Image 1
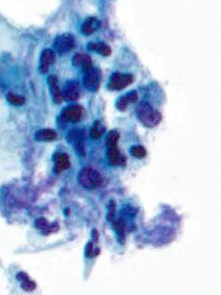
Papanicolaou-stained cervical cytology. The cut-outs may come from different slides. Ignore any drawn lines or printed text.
Finding: polymorphonuclear neutrophil(s)
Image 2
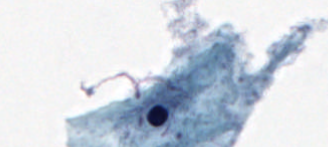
Finding: intermediate squamous cell(s)
Category: normal cellular component
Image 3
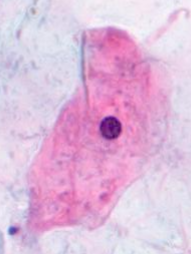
Finding: superficial squamous cell(s)
Category: normal cellular component
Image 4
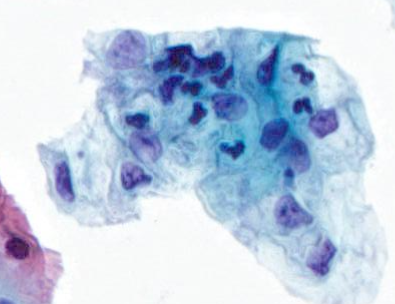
Finding: ASC-US
Category: epithelial cell abnormality, squamous
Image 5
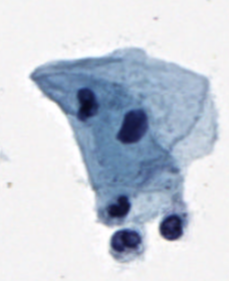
Finding: intermediate squamous cell(s)
Category: normal cellular component